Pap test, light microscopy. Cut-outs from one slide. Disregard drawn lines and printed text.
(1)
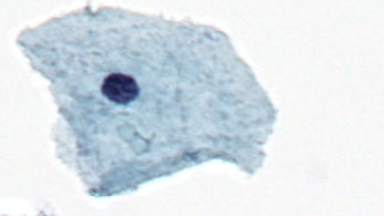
The finding here is intermediate squamous cell(s).
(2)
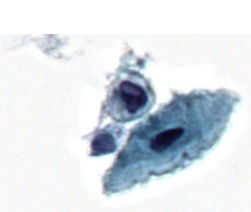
Atypical endocervical cells, NOS. Category: epithelial cell abnormality, glandular.
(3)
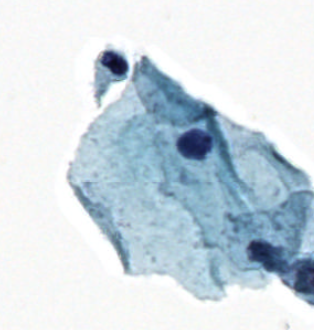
Seen here: intermediate squamous cell(s) (category: normal cellular component).
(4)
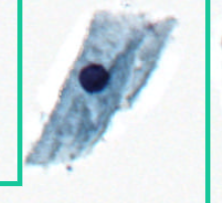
Interpretation: intermediate squamous cell(s).
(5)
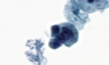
Read as atypical glandular cells, favor neoplastic.
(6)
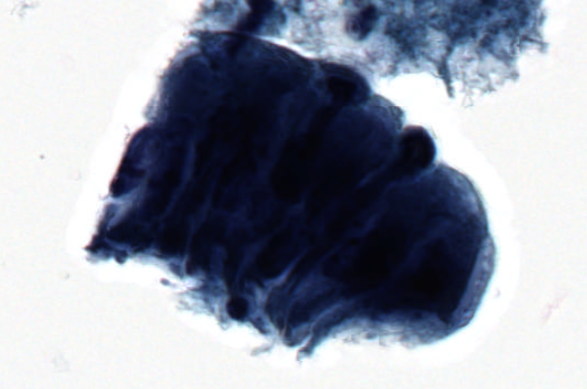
Interpretation: atypical endocervical cells, favor neoplastic.
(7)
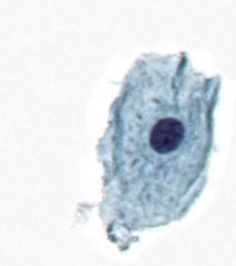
Read as intermediate squamous cell(s).
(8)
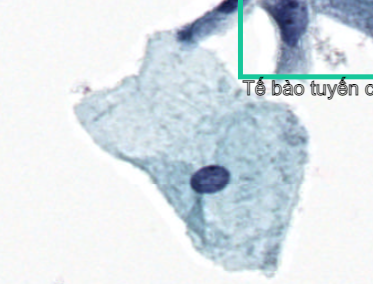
Interpretation: intermediate squamous cell(s).